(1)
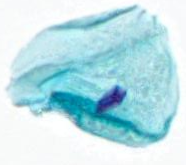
Pap test, light microscopy.
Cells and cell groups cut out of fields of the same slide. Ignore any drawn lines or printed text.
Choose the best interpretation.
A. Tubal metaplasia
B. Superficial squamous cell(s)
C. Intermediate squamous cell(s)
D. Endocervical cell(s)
C. Intermediate squamous cell(s)
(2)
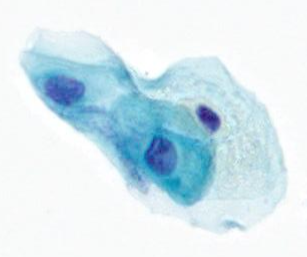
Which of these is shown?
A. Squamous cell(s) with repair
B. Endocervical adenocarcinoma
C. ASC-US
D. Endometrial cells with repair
C. ASC-US
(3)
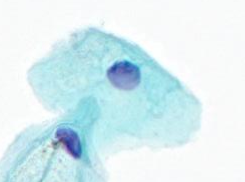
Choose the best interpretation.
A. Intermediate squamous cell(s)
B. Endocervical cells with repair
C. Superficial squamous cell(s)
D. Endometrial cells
A. Intermediate squamous cell(s)